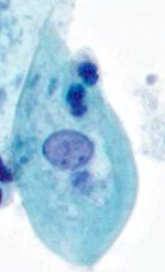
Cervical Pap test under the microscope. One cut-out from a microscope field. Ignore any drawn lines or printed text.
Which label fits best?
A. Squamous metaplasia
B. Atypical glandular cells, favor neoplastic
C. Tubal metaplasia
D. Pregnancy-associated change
A. Squamous metaplasia